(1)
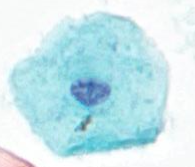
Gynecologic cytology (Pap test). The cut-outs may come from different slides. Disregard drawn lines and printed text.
Intermediate squamous cell(s). Category: normal cellular component.
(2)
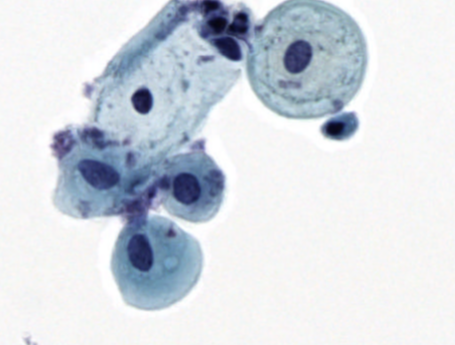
The finding here is parabasal cell(s).
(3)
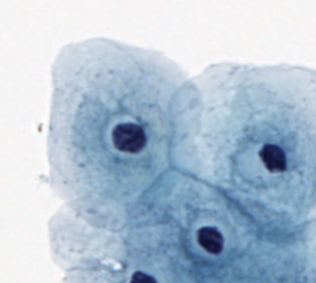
This shows intermediate squamous cell(s).
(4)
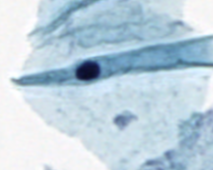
The finding here is superficial squamous cell(s).
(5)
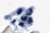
This shows neutrophil(s).
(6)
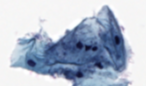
Seen here: shift in flora suggestive of bacterial vaginosis (category: organism).